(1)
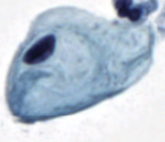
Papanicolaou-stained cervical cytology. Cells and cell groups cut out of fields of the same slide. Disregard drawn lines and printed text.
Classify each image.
Superficial squamous cell(s). Category: normal cellular component.
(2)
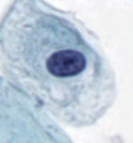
Read as intermediate squamous cell(s).
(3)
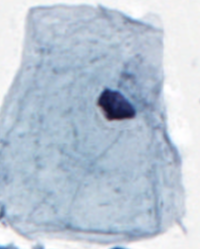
Intermediate squamous cell(s). Category: normal cellular component.